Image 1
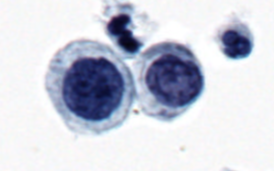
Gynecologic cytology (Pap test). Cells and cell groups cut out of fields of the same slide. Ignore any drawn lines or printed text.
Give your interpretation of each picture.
Interpretation: HSIL.
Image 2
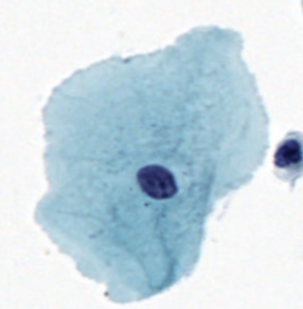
Read as intermediate squamous cell(s).
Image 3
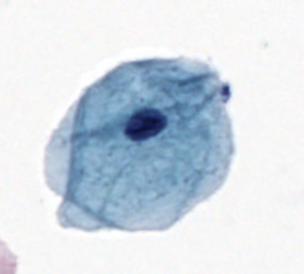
Intermediate squamous cell(s). Category: normal cellular component.
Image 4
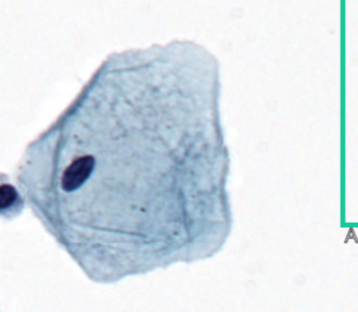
This shows intermediate squamous cell(s).
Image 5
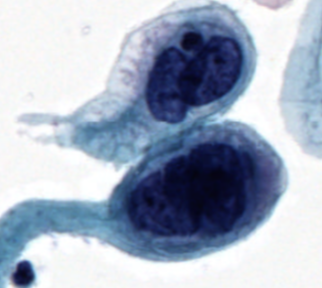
Read as HSIL.
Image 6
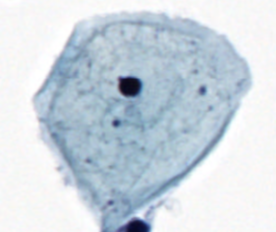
Superficial squamous cell(s). Category: normal cellular component.